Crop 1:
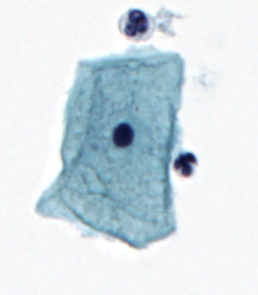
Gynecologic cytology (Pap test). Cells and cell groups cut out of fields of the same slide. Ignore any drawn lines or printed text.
{"finding": "superficial squamous cell(s)", "category": "normal cellular component"}
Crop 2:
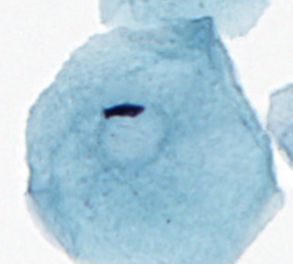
{"finding": "superficial squamous cell(s)", "category": "normal cellular component"}